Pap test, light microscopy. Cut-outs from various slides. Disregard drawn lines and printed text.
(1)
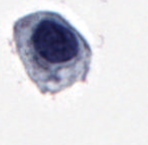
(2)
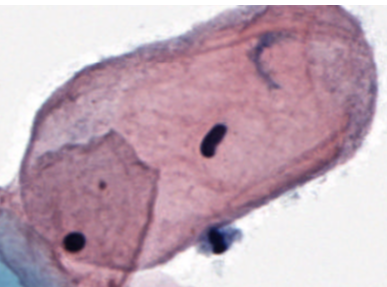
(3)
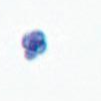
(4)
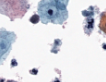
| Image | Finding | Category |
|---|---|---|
| 1 | parabasal cell(s) | normal cellular component |
| 2 | superficial squamous cell(s) | normal cellular component |
| 3 | neutrophil(s) | - |
| 4 | Trichomonas vaginalis | organism |